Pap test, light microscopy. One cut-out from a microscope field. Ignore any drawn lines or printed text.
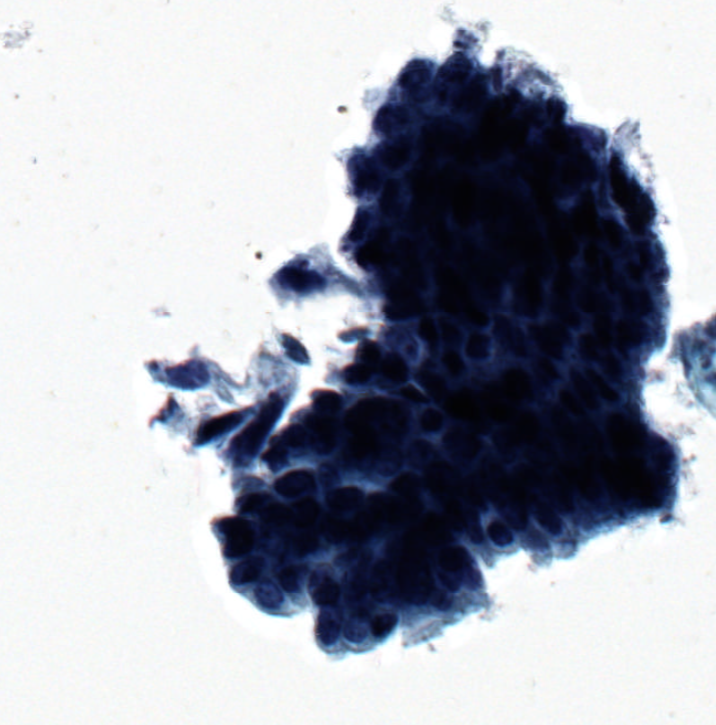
Finding: atypical glandular cells, favor neoplastic (AGC-FN)
Category: epithelial cell abnormality, glandular